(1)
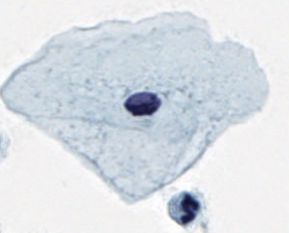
Papanicolaou-stained cervical cytology.
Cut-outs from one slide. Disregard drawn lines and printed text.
The finding here is superficial squamous cell(s).
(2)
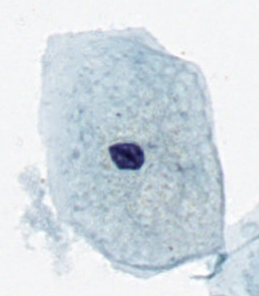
This shows superficial squamous cell(s).
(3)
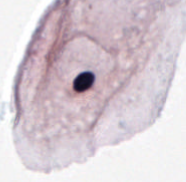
Read as superficial squamous cell(s).
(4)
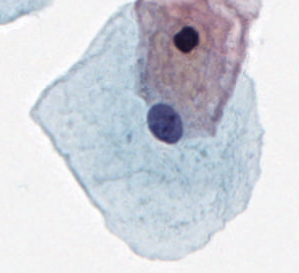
Interpretation: intermediate squamous cell(s).
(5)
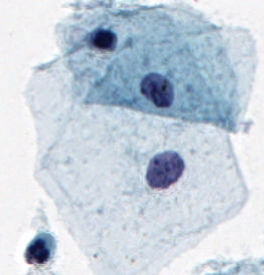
The finding here is intermediate squamous cell(s).